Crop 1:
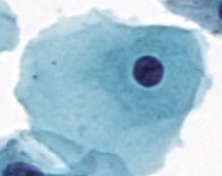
Cervical Pap test under the microscope.
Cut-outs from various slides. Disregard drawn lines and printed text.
Intermediate squamous cell(s).
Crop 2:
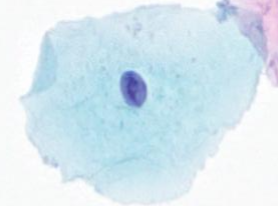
Seen here: intermediate squamous cell(s) (category: normal cellular component).
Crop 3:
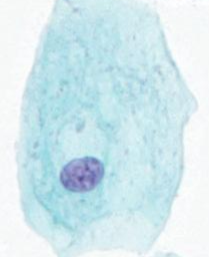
This shows intermediate squamous cell(s).
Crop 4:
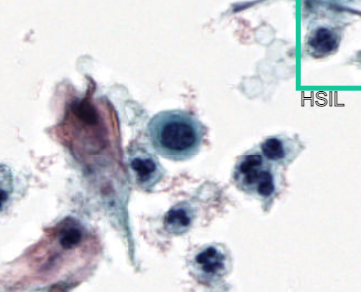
Atypical squamous cells, cannot exclude HSIL (ASC-H). Category: epithelial cell abnormality, squamous.